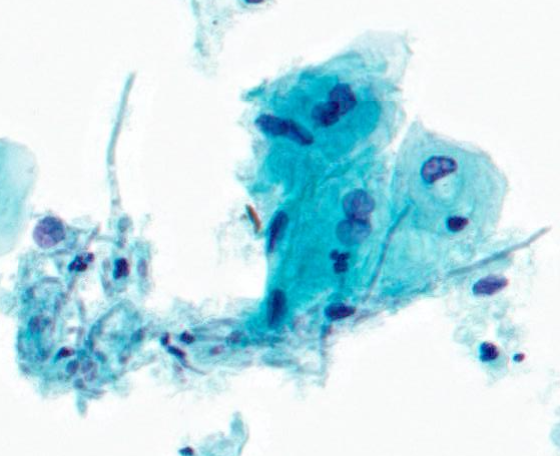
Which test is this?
Cervical cytology, Papanicolaou stain.
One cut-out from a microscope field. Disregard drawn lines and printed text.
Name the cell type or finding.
Seen here: fungal organisms morphologically consistent with Candida spp. (category: organism).